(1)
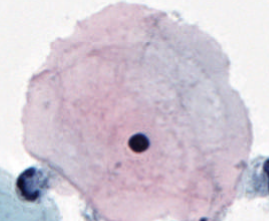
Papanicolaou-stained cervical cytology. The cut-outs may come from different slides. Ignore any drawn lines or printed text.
Superficial squamous cell(s). Category: normal cellular component.
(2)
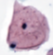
Seen here: superficial squamous cell(s) (category: normal cellular component).
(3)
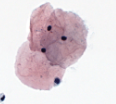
Superficial squamous cell(s).
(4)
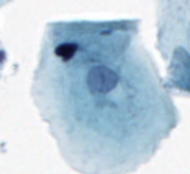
Read as intermediate squamous cell(s).
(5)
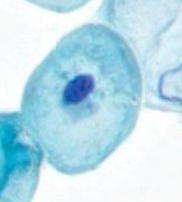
This shows intermediate squamous cell(s).